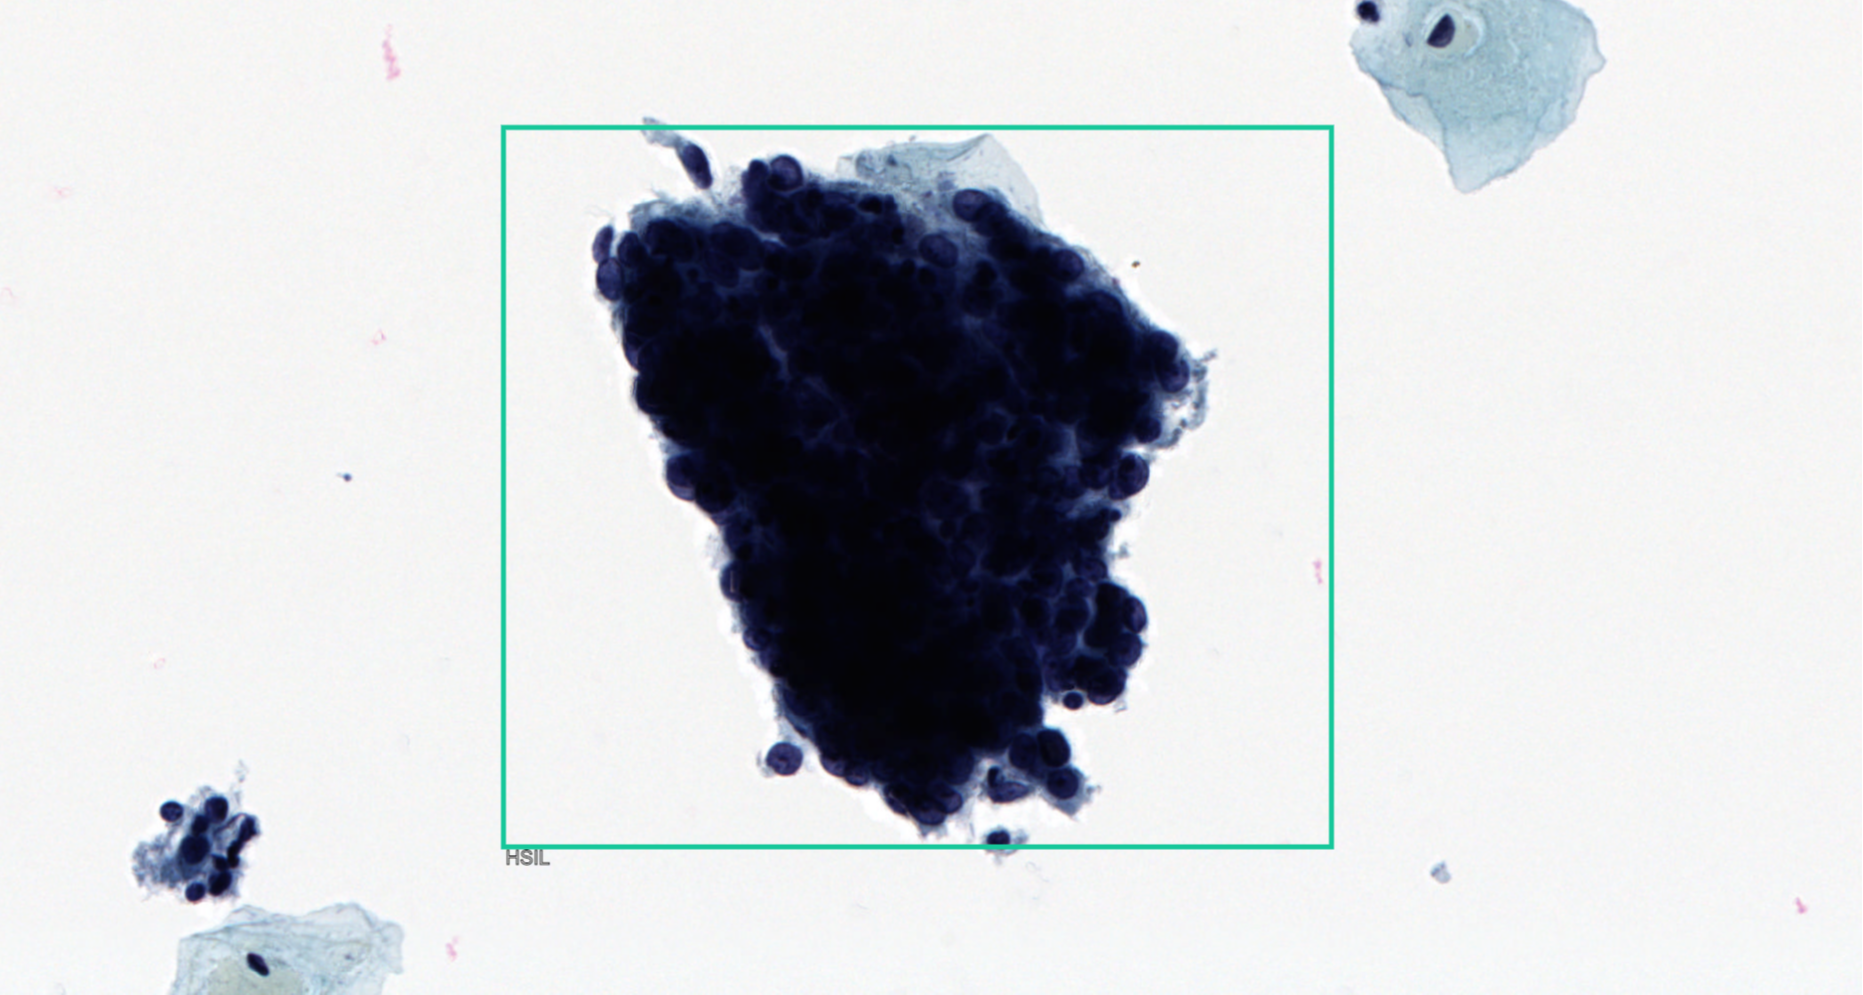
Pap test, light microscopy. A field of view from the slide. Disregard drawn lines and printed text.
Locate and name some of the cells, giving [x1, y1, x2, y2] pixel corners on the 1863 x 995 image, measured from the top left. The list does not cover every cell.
Superficial squamous cell(s) at [136, 897, 394, 987]
Intermediate squamous cell(s) at [1322, 4, 1622, 188]